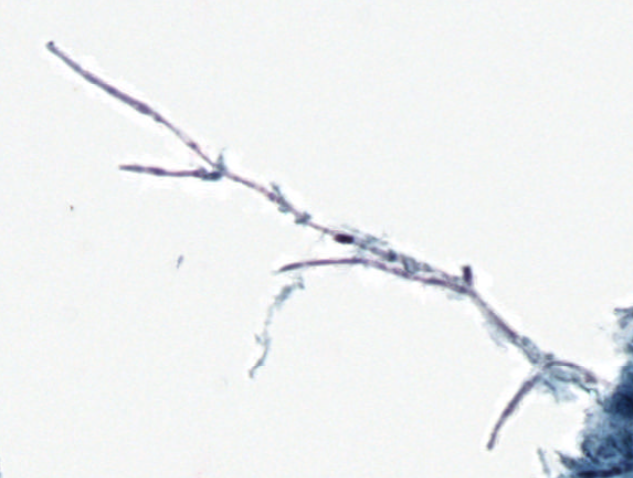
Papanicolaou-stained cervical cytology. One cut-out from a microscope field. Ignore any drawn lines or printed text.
Finding: Candida spp.
Category: organism